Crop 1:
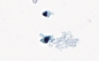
Pap test, light microscopy.
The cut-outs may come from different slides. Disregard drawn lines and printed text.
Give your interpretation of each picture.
Read as polymorphonuclear neutrophil(s).
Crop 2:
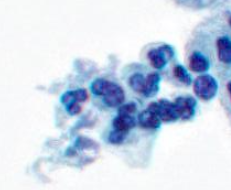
Polymorphonuclear neutrophil(s).
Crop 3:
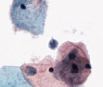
Trichomonas vaginalis. Category: organism.
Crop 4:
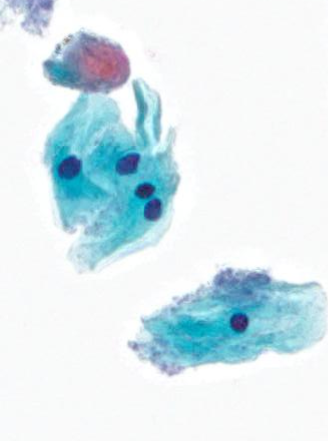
Seen here: intermediate squamous cell(s) (category: normal cellular component).
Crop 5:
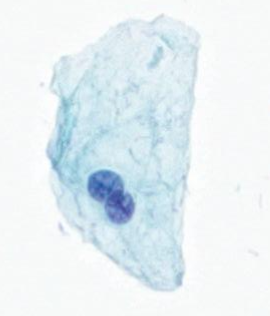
Seen here: ASC-US (category: epithelial cell abnormality, squamous).